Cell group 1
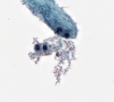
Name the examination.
Gynecologic cytology (Pap test).
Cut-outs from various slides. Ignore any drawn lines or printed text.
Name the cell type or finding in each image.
Candida spp. Category: organism.
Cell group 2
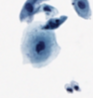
Read as intermediate squamous cell(s).
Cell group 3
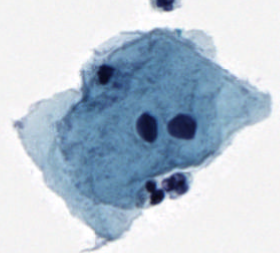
Intermediate squamous cell(s). Category: normal cellular component.
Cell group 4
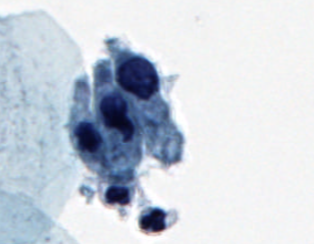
Endocervical cell(s). Category: normal cellular component.
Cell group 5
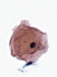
Superficial squamous cell(s). Category: normal cellular component.